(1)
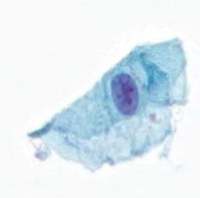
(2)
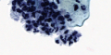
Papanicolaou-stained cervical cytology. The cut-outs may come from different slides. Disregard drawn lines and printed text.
{"image_1": "intermediate squamous cell(s)", "image_2": "neutrophil(s)"}